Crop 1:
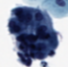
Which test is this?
Papanicolaou-stained cervical cytology.
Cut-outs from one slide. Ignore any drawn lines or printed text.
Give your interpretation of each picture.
Interpretation: endocervical glandular cell(s).
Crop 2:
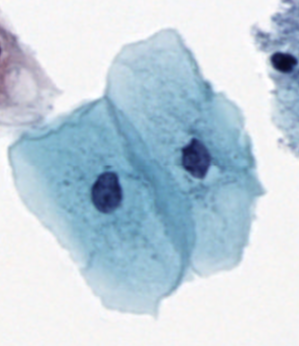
The finding here is intermediate squamous cell(s).
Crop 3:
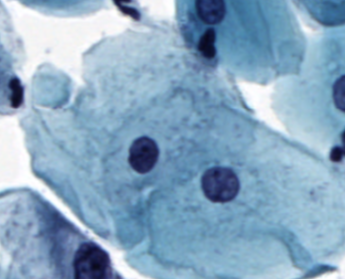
Intermediate squamous cell(s).
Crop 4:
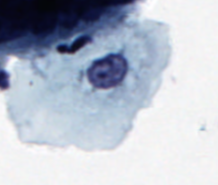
This shows intermediate squamous cell(s).